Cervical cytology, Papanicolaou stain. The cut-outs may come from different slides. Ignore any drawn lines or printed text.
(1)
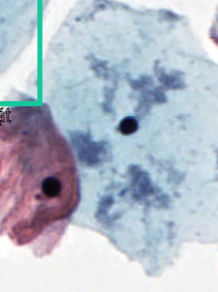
This shows superficial squamous cell(s).
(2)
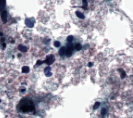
Interpretation: HSIL.